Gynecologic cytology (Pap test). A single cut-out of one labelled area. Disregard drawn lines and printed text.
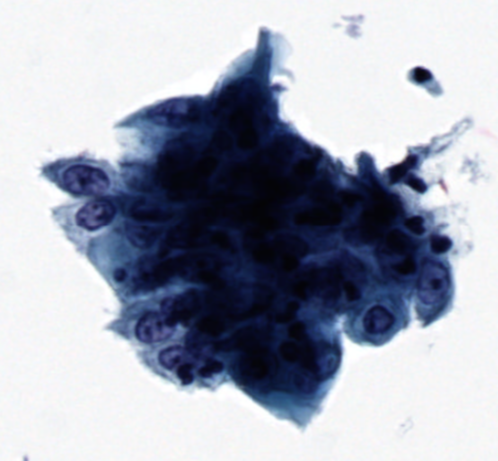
{"finding": "endocervical cell(s)", "category": "normal cellular component"}